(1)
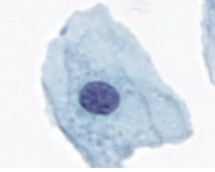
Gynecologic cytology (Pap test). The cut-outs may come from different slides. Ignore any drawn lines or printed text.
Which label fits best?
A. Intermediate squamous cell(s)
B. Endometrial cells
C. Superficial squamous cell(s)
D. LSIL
A. Intermediate squamous cell(s)
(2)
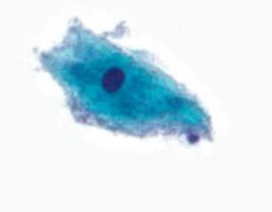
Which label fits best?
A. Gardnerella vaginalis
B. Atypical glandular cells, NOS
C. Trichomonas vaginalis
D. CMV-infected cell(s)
A. Gardnerella vaginalis